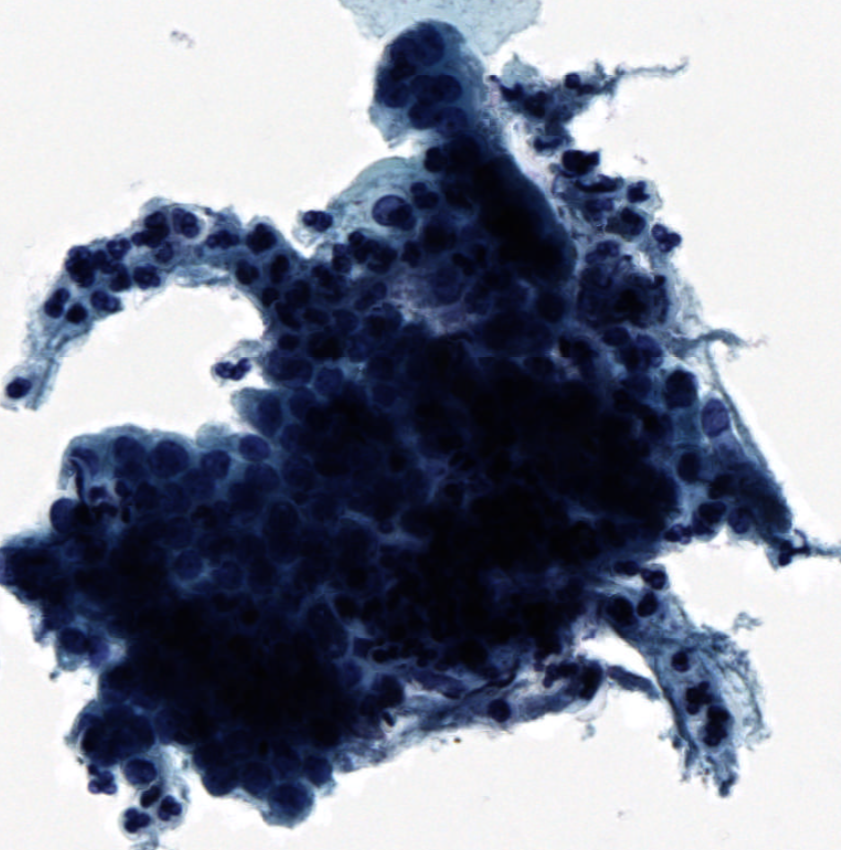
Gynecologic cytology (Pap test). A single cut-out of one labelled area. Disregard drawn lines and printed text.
Endocervical glandular cell(s). Category: normal cellular component.